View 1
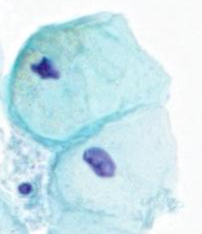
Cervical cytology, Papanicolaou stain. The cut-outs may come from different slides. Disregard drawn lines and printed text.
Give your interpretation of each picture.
Seen here: intermediate squamous cell(s) (category: normal cellular component).
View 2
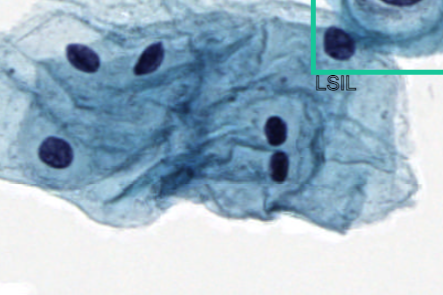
Interpretation: intermediate squamous cell(s).
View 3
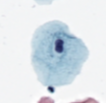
Intermediate squamous cell(s).